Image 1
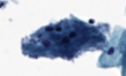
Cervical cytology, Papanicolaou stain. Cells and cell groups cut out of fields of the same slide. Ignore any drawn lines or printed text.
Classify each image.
Read as Gardnerella vaginalis (shift in flora suggestive of bacterial vaginosis).
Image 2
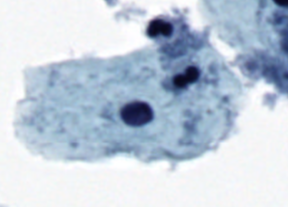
This shows superficial squamous cell(s).
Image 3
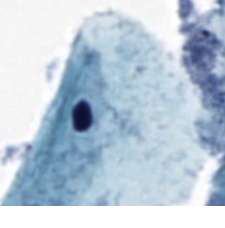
Superficial squamous cell(s).
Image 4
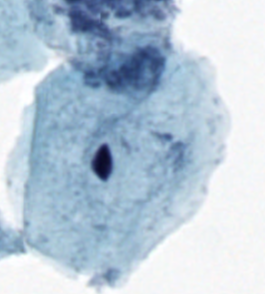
Read as superficial squamous cell(s).